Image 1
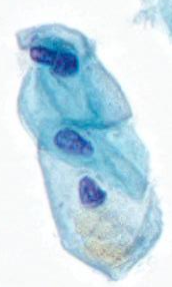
Pap test, light microscopy.
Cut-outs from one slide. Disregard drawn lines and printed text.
{"finding": "intermediate squamous cell(s)", "category": "normal cellular component"}
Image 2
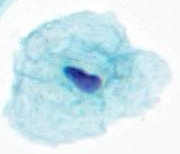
{"finding": "intermediate squamous cell(s)", "category": "normal cellular component"}
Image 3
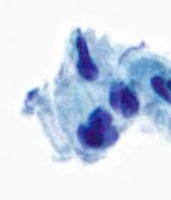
{"finding": "endocervical cell(s)", "category": "normal cellular component"}
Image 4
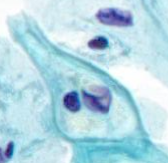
{"finding": "ASC-US", "category": "epithelial cell abnormality, squamous"}
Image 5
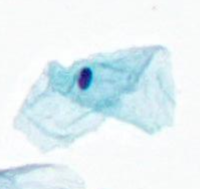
{"finding": "intermediate squamous cell(s)", "category": "normal cellular component"}